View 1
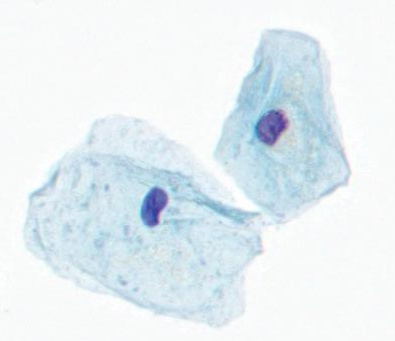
Cervical cytology, Papanicolaou stain.
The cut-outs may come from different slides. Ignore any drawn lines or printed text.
Finding: intermediate squamous cell(s)
Category: normal cellular component
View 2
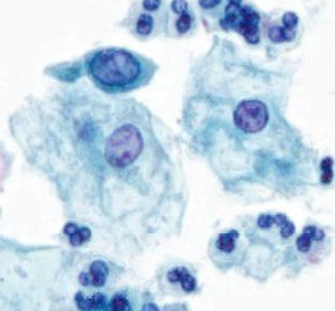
Finding: atypical squamous cells of undetermined significance (ASC-US)
Category: epithelial cell abnormality, squamous
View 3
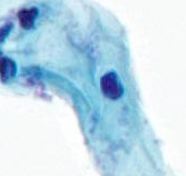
Finding: superficial squamous cell(s)
Category: normal cellular component